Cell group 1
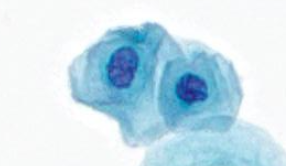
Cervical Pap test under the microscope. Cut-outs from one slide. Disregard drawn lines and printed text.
{"finding": "intermediate squamous cell(s)", "category": "normal cellular component"}
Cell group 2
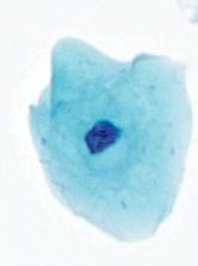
{"finding": "intermediate squamous cell(s)", "category": "normal cellular component"}
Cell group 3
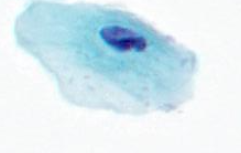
{"finding": "intermediate squamous cell(s)", "category": "normal cellular component"}
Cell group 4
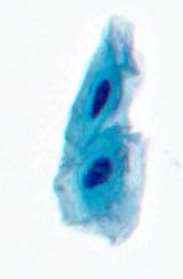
{"finding": "superficial squamous cell(s)", "category": "normal cellular component"}
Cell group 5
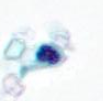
{"finding": "neutrophil(s)"}